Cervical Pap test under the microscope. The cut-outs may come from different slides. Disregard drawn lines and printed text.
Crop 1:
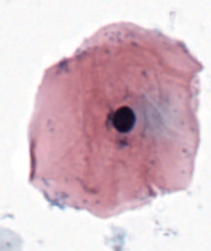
{"finding": "superficial squamous cell(s)", "category": "normal cellular component"}
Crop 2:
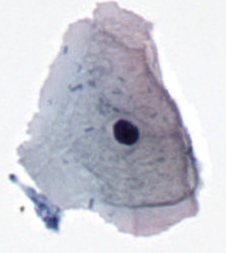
{"finding": "superficial squamous cell(s)", "category": "normal cellular component"}
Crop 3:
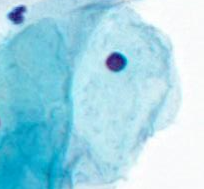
{"finding": "superficial squamous cell(s)", "category": "normal cellular component"}
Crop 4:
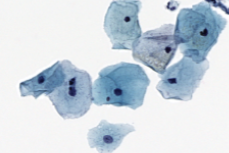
{"finding": "intermediate squamous cell(s)", "category": "normal cellular component"}
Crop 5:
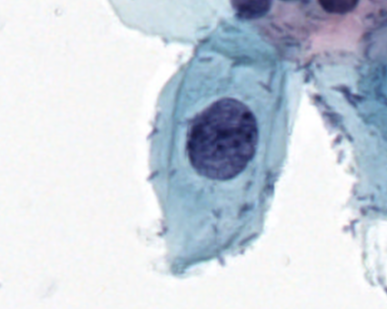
{"finding": "LSIL", "category": "epithelial cell abnormality, squamous"}